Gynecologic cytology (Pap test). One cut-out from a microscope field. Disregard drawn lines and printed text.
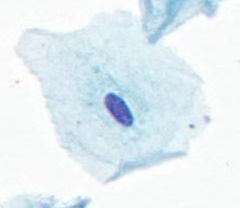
Intermediate squamous cell(s). Category: normal cellular component.